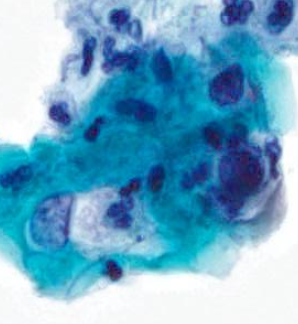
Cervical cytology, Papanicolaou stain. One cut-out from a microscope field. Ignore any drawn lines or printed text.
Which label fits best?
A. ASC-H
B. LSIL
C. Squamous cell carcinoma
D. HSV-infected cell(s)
B. LSIL